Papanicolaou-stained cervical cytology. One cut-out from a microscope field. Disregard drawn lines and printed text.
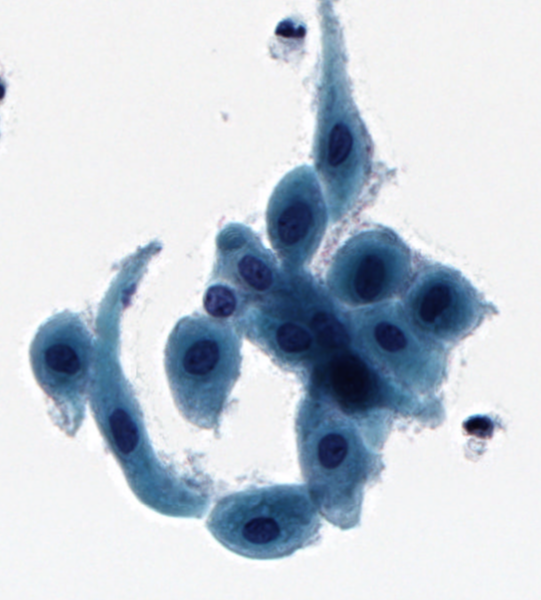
Squamous metaplasia. Category: non-neoplastic finding.